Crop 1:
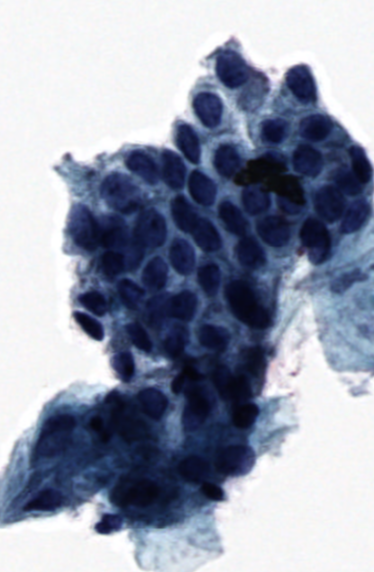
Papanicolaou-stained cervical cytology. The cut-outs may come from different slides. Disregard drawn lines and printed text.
This shows endocervical glandular cell(s).
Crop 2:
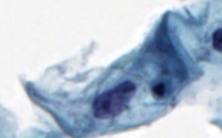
The finding here is intermediate squamous cell(s).
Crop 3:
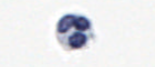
Polymorphonuclear neutrophil(s).
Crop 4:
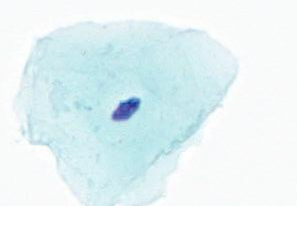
Interpretation: intermediate squamous cell(s).
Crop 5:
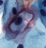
Seen here: low-grade squamous intraepithelial lesion (LSIL) (category: epithelial cell abnormality, squamous).